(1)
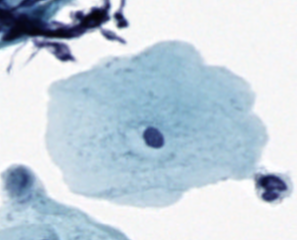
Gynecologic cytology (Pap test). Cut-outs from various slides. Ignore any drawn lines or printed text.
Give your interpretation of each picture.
Superficial squamous cell(s).
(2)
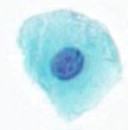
Read as intermediate squamous cell(s).
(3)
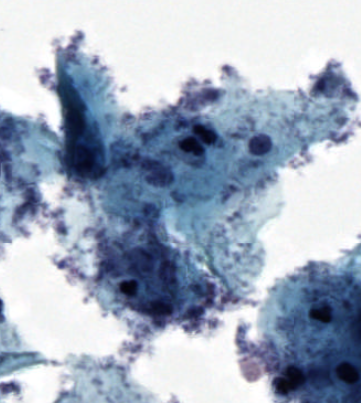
Shift in flora suggestive of bacterial vaginosis. Category: organism.
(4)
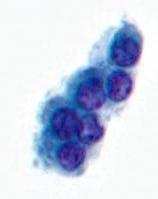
Seen here: endocervical glandular cell(s) (category: normal cellular component).
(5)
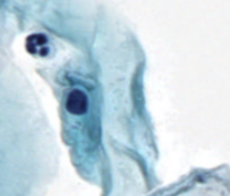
Interpretation: superficial squamous cell(s).
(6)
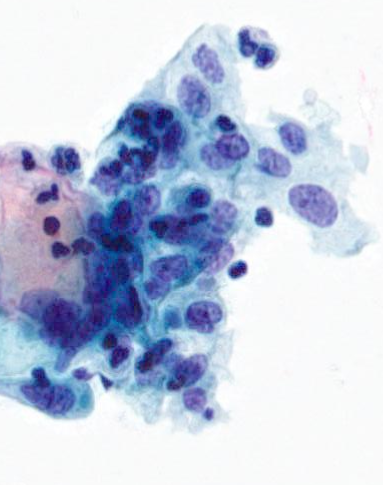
This shows HSIL.
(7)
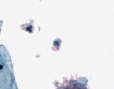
Trichomonas vaginalis.
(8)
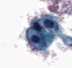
Parabasal cell(s).